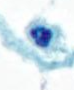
Papanicolaou-stained cervical cytology.
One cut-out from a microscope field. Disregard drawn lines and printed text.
Neutrophil(s).